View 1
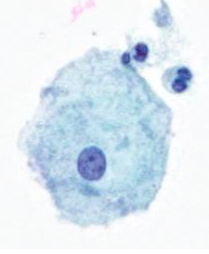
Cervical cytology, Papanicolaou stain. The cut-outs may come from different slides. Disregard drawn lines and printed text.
Intermediate squamous cell(s).
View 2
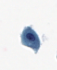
Read as squamous metaplasia.
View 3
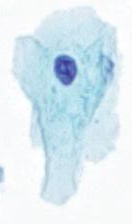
Read as intermediate squamous cell(s).
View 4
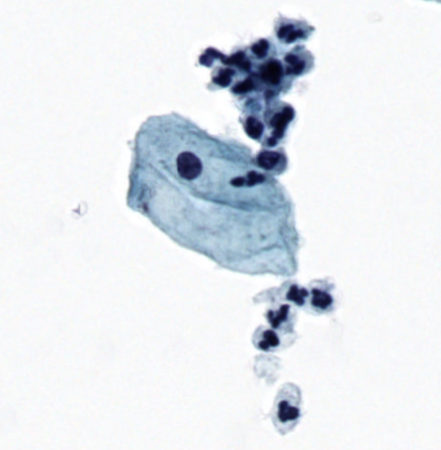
Intermediate squamous cell(s).
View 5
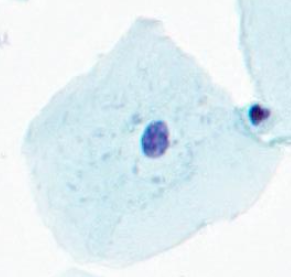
Seen here: intermediate squamous cell(s) (category: normal cellular component).
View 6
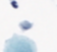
Read as Trichomonas vaginalis.
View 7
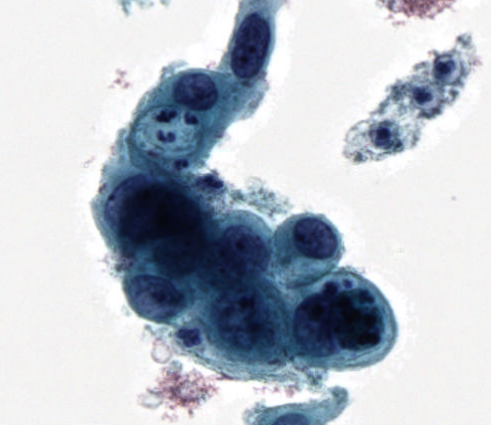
Read as high-grade squamous intraepithelial lesion (HSIL).
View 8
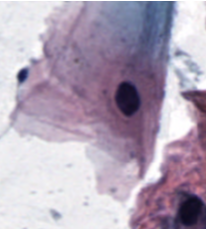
Interpretation: superficial squamous cell(s).